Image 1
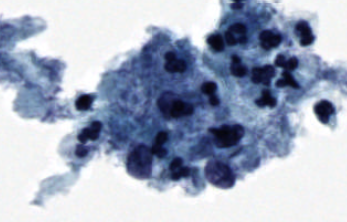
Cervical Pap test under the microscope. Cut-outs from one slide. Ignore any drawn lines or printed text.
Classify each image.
Read as polymorphonuclear neutrophil(s).
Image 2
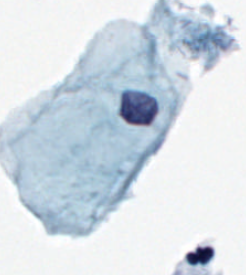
Intermediate squamous cell(s).
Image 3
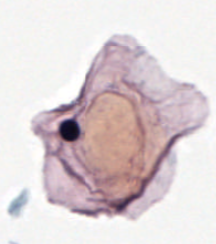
This shows superficial squamous cell(s).